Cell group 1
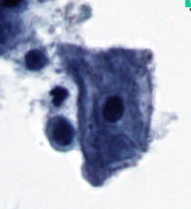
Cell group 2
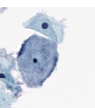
Cervical cytology, Papanicolaou stain.
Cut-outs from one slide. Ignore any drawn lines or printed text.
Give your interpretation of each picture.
Cell group 1: shift in flora suggestive of bacterial vaginosis
Cell group 2: shift in flora suggestive of bacterial vaginosis